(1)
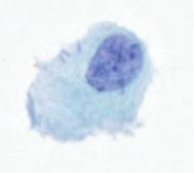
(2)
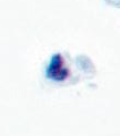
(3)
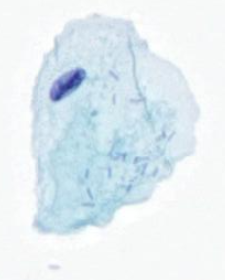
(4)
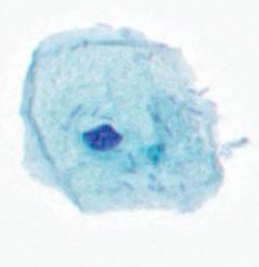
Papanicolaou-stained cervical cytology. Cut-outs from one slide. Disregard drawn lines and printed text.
Image 1: ASC-US
Image 2: neutrophil(s)
Image 3: superficial squamous cell(s)
Image 4: intermediate squamous cell(s)